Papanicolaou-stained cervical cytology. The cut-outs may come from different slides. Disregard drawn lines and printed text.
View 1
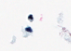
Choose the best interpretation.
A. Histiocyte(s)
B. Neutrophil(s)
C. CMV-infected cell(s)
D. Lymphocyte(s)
B. Neutrophil(s)
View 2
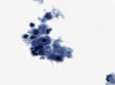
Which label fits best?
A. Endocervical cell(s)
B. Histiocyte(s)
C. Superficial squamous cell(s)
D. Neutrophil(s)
D. Neutrophil(s)
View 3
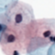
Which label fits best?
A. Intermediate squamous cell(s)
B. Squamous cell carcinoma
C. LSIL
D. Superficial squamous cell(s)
D. Superficial squamous cell(s)